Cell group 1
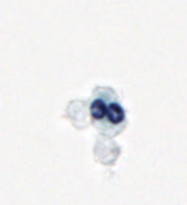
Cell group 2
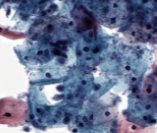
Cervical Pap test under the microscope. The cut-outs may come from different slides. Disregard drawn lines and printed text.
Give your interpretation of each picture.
Cell group 1: neutrophil(s)
Cell group 2: Gardnerella vaginalis